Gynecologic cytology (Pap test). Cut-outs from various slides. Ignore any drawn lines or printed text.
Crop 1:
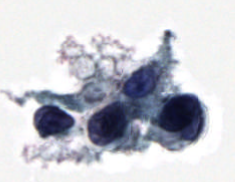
High-grade squamous intraepithelial lesion (HSIL).
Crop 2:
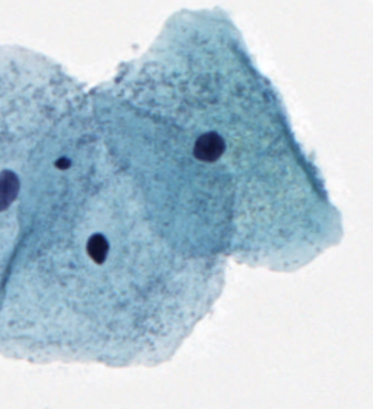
Seen here: superficial squamous cell(s) (category: normal cellular component).
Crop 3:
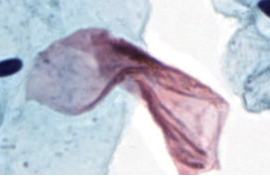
Superficial squamous cell(s).